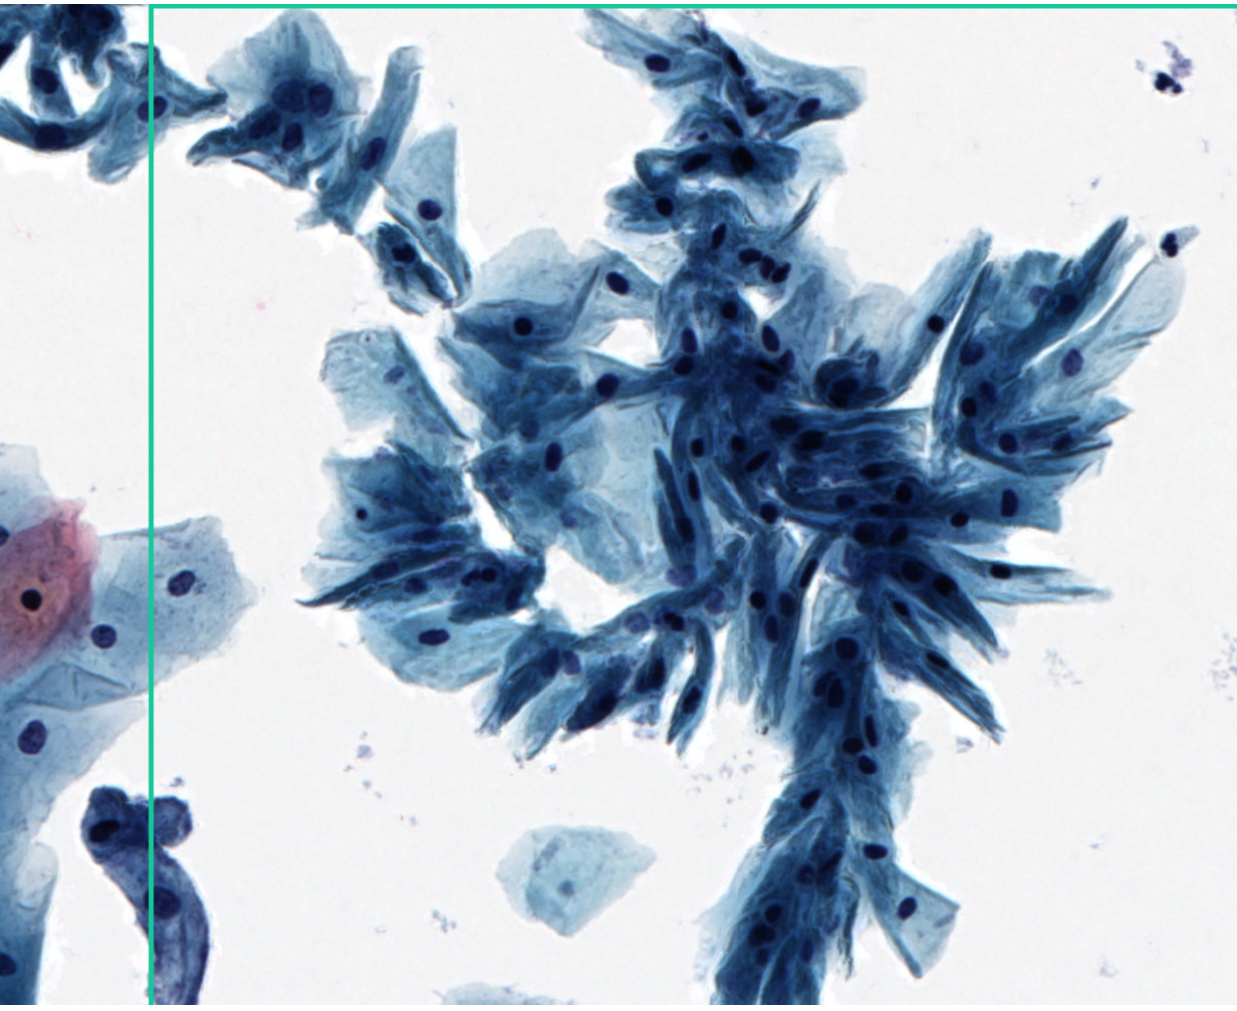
Cervical cytology, Papanicolaou stain.
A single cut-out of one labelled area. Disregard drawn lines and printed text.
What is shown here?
Read as Candida spp.